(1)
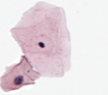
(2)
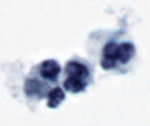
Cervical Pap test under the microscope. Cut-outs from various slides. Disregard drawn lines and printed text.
Image 1: superficial squamous cell(s)
Image 2: polymorphonuclear neutrophil(s)